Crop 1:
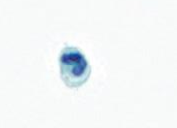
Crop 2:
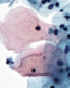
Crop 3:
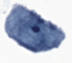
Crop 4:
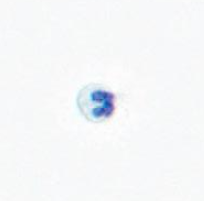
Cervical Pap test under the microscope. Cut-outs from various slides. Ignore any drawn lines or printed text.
{"crop_1": "neutrophil(s)", "crop_2": "superficial squamous cell(s)", "crop_3": "Gardnerella vaginalis", "crop_4": "neutrophil(s)"}